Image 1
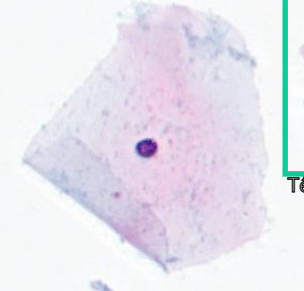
Gynecologic cytology (Pap test).
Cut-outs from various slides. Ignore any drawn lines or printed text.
This shows superficial squamous cell(s).
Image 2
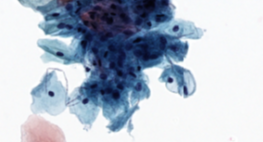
This shows intermediate squamous cell(s).
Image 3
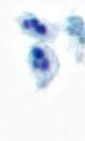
This shows polymorphonuclear neutrophil(s).
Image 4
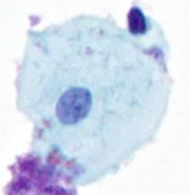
Intermediate squamous cell(s).
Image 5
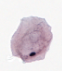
The finding here is superficial squamous cell(s).